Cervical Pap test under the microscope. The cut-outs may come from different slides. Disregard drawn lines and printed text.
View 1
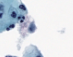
{"finding": "Trichomonas vaginalis", "category": "organism"}
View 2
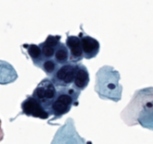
{"finding": "adenocarcinoma in situ", "category": "epithelial cell abnormality, glandular"}